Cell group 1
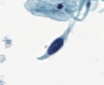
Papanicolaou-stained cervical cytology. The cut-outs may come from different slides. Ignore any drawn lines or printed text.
Read as HSIL.
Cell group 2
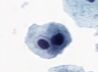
ASC-H. Category: epithelial cell abnormality, squamous.